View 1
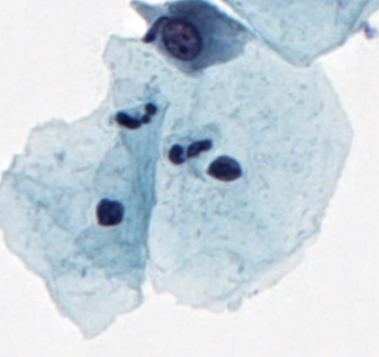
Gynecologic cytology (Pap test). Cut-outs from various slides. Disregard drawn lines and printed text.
Interpretation: superficial squamous cell(s).
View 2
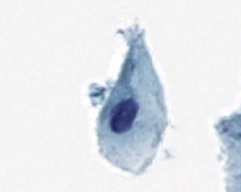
Intermediate squamous cell(s).
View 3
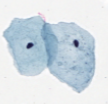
Read as superficial squamous cell(s).
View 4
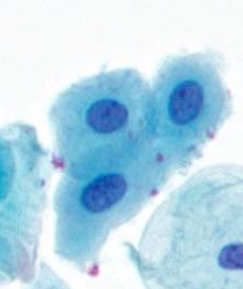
Squamous metaplasia.